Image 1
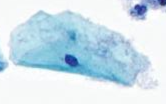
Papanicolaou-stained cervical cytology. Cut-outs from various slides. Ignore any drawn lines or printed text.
{"finding": "intermediate squamous cell(s)", "category": "normal cellular component"}
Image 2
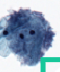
{"finding": "Gardnerella vaginalis", "category": "organism"}